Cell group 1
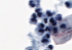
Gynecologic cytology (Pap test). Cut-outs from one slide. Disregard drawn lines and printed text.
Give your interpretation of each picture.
Interpretation: polymorphonuclear neutrophil(s).
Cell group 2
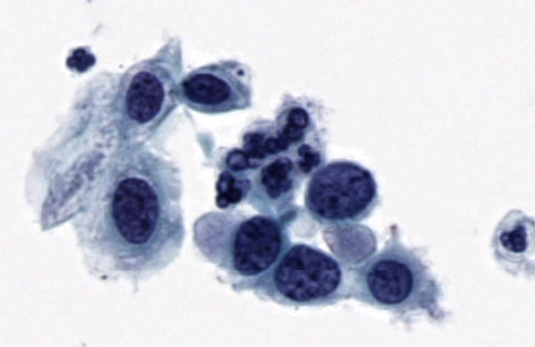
Interpretation: ASC-H.
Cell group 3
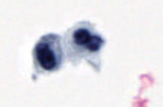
The finding here is polymorphonuclear neutrophil(s).
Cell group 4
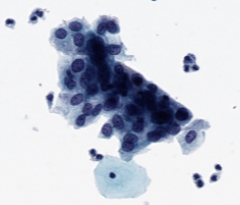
ASC-H.
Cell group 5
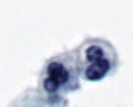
Polymorphonuclear neutrophil(s).